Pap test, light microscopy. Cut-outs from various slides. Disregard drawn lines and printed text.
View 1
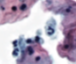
Read as Trichomonas vaginalis.
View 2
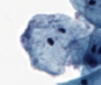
Gardnerella vaginalis. Category: organism.
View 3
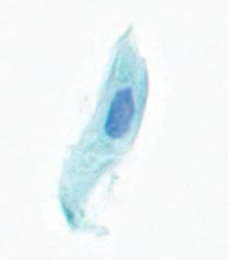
The finding here is squamous metaplasia.